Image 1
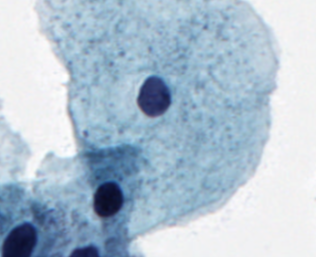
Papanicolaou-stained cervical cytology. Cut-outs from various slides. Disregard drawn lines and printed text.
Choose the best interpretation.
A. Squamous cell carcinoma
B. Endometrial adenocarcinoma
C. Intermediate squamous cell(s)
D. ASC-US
C. Intermediate squamous cell(s)
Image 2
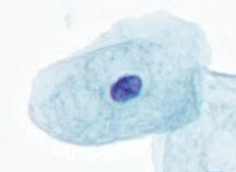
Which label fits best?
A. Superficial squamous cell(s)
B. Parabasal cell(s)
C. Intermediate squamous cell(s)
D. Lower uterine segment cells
C. Intermediate squamous cell(s)
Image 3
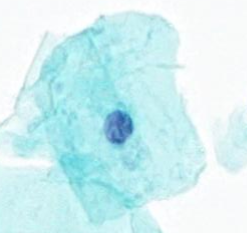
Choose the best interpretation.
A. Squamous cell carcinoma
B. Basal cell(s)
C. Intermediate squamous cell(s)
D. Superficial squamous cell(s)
C. Intermediate squamous cell(s)